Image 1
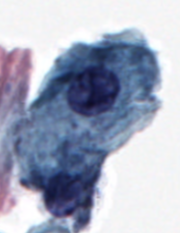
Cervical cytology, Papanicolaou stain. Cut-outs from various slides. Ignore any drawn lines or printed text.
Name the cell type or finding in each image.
This shows ASC-US.
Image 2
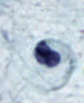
The finding here is polymorphonuclear neutrophil(s).
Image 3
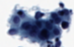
Seen here: high-grade squamous intraepithelial lesion (HSIL) (category: epithelial cell abnormality, squamous).
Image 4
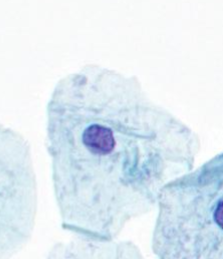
LSIL. Category: epithelial cell abnormality, squamous.
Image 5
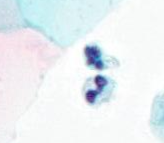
Read as polymorphonuclear neutrophil(s).
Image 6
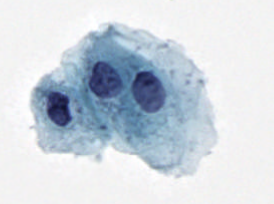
Interpretation: intermediate squamous cell(s).